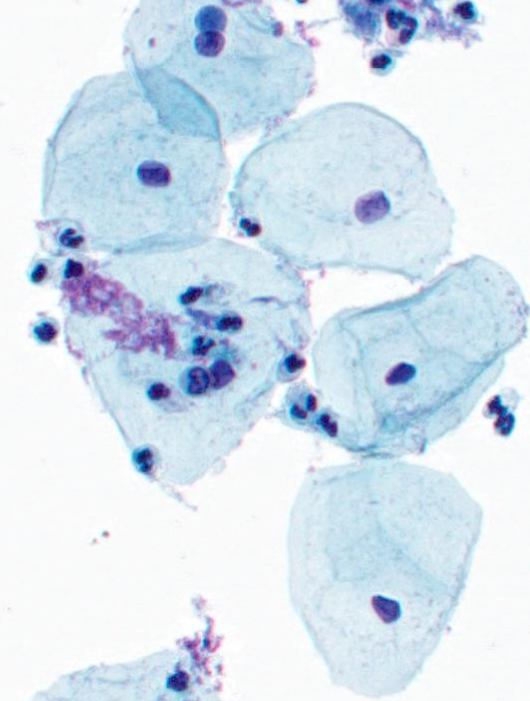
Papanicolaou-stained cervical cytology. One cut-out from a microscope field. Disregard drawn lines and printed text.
Interpretation: intermediate squamous cell(s).